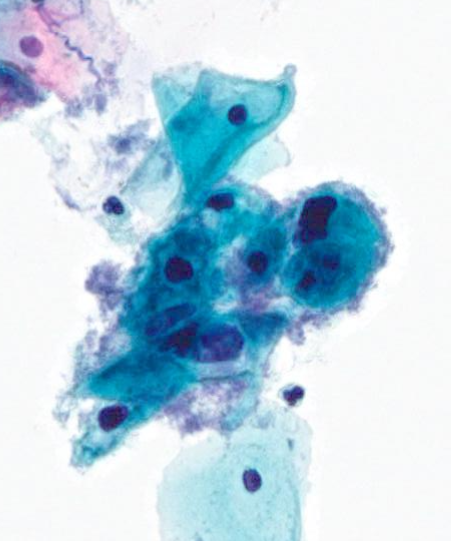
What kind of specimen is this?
Papanicolaou-stained cervical cytology.
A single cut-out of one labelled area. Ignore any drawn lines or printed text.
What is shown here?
Read as low-grade squamous intraepithelial lesion (LSIL).